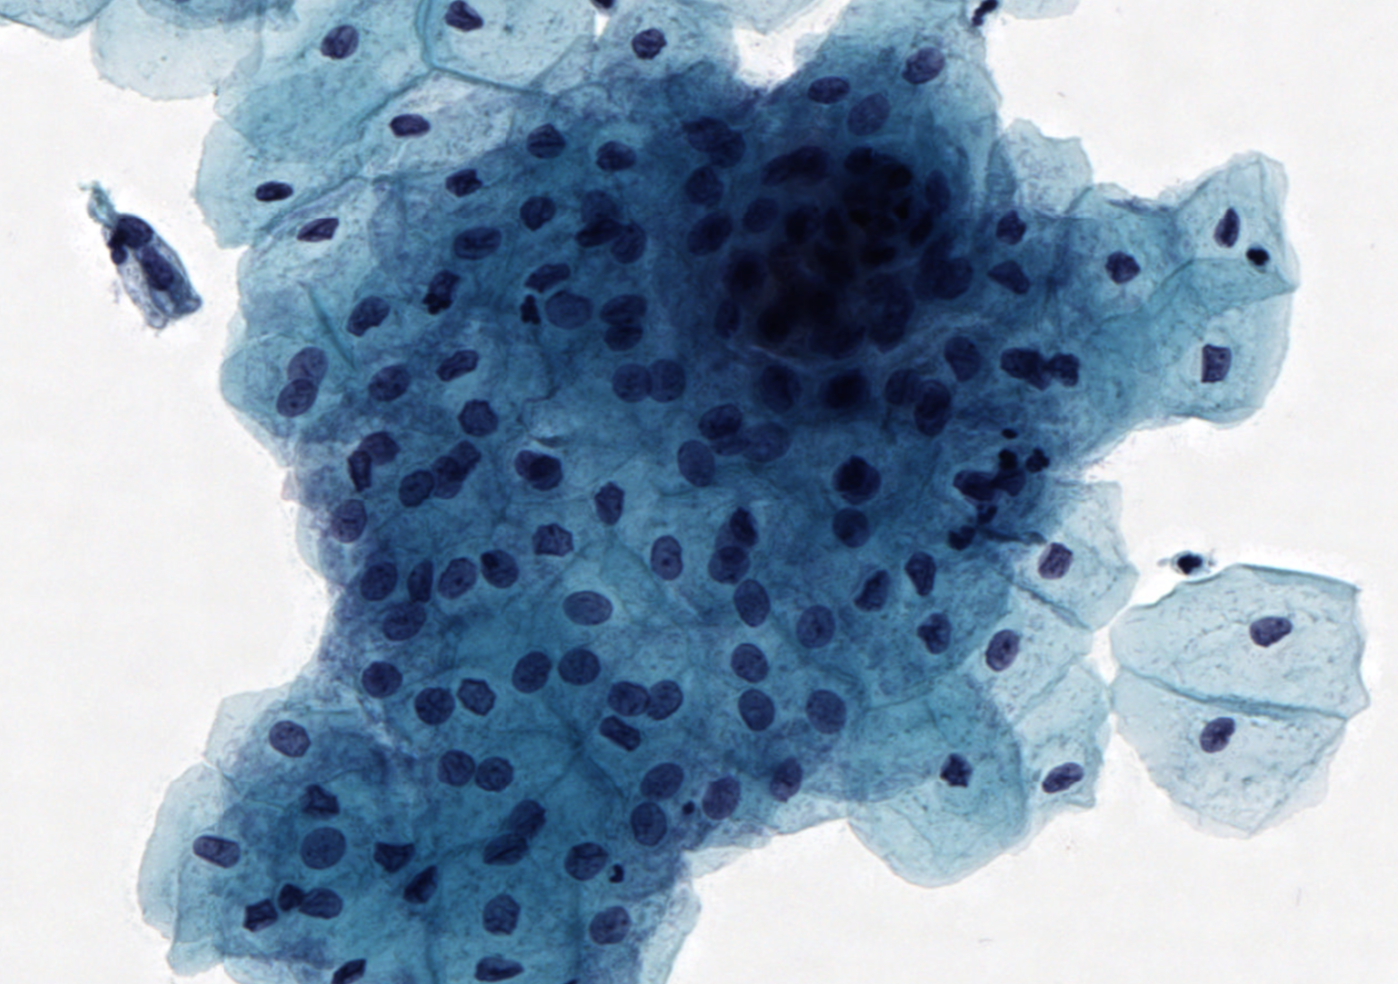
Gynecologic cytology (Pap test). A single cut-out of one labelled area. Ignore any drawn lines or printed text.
Read as intermediate squamous cell(s).